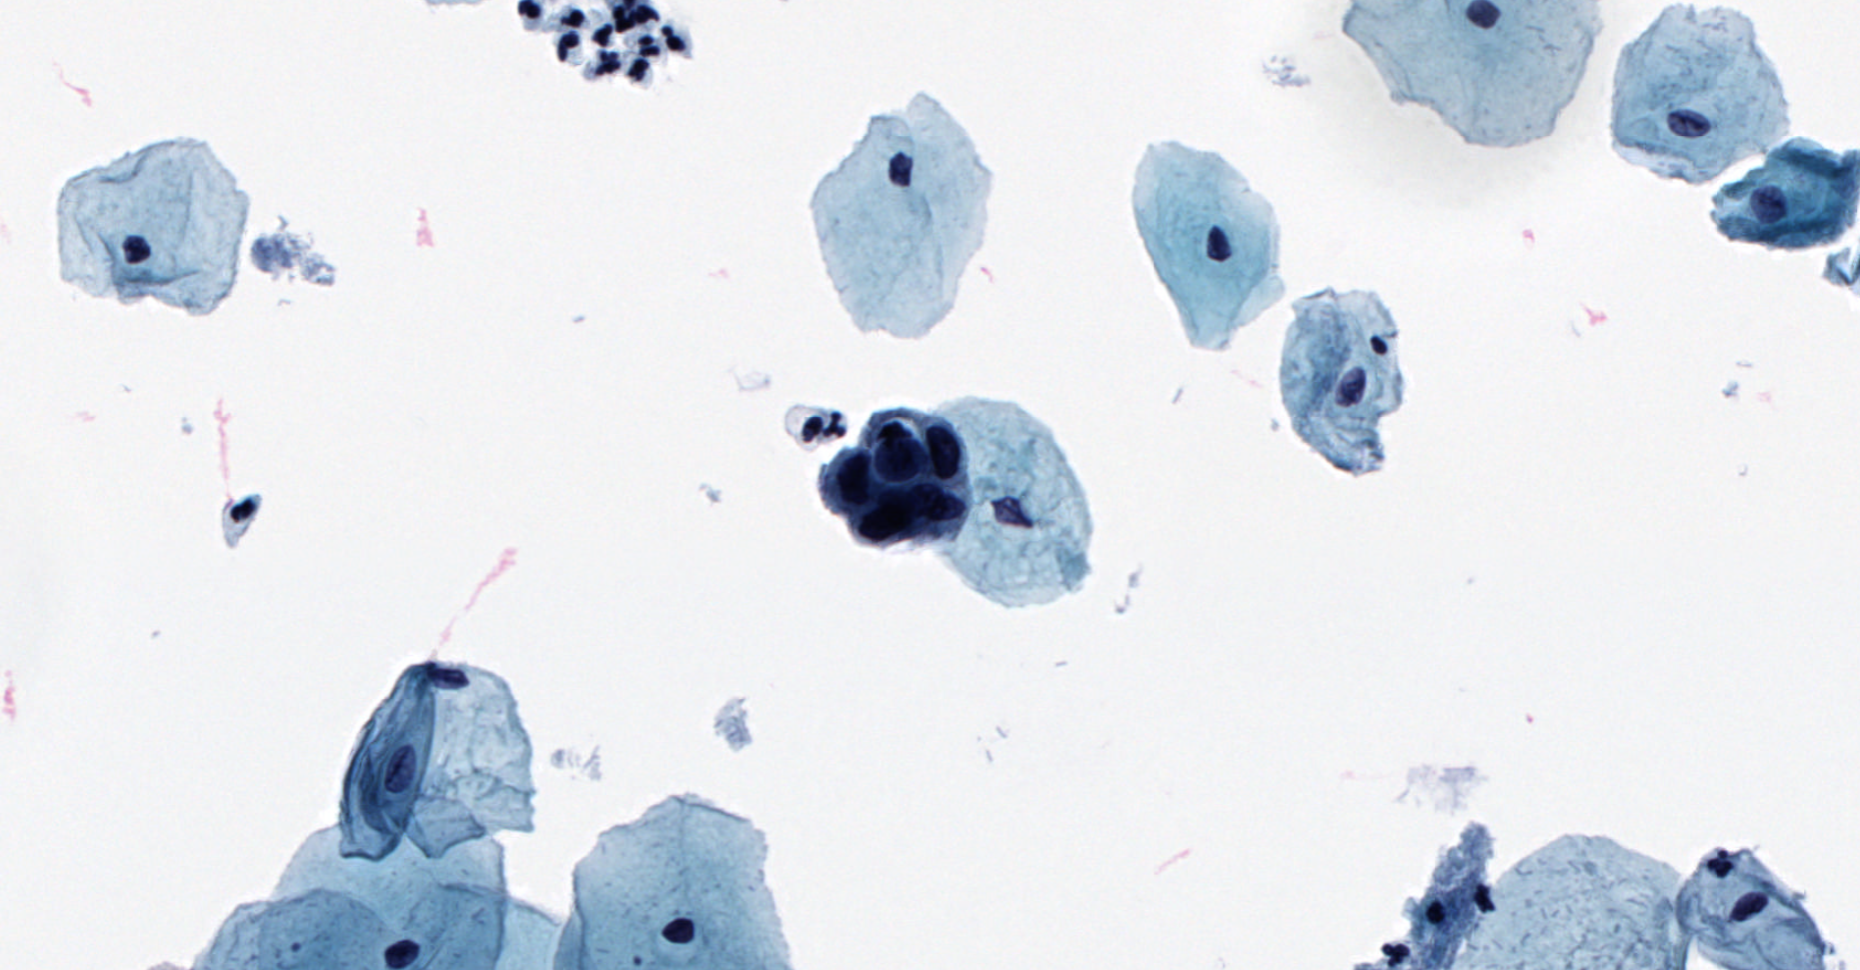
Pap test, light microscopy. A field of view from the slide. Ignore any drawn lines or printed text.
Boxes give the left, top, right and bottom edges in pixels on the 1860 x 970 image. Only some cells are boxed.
1. Intermediate squamous cell(s): left=0, top=108, right=341, bottom=447
2. Intermediate squamous cell(s): left=140, top=643, right=559, bottom=970
3. Intermediate squamous cell(s): left=548, top=716, right=857, bottom=970
4. High-grade squamous intraepithelial lesion (HSIL): left=741, top=381, right=1086, bottom=598
5. Intermediate squamous cell(s): left=771, top=82, right=1010, bottom=355
6. Intermediate squamous cell(s): left=1101, top=136, right=1320, bottom=359
7. Intermediate squamous cell(s): left=1619, top=0, right=1860, bottom=302